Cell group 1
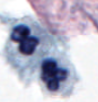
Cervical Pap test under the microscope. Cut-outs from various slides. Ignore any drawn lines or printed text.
{"finding": "neutrophil(s)"}
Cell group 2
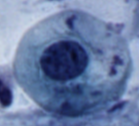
{"finding": "ASC-US", "category": "epithelial cell abnormality, squamous"}
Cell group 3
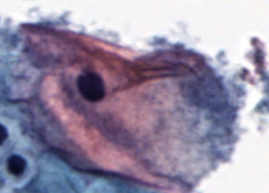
{"finding": "superficial squamous cell(s)", "category": "normal cellular component"}
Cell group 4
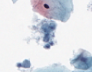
{"finding": "Trichomonas vaginalis", "category": "organism"}
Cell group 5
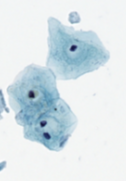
{"finding": "superficial squamous cell(s)", "category": "normal cellular component"}
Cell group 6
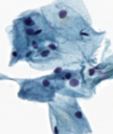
{"finding": "ASC-US", "category": "epithelial cell abnormality, squamous"}
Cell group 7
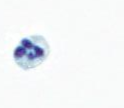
{"finding": "neutrophil(s)"}
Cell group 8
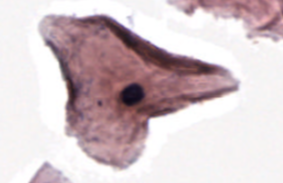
{"finding": "superficial squamous cell(s)", "category": "normal cellular component"}